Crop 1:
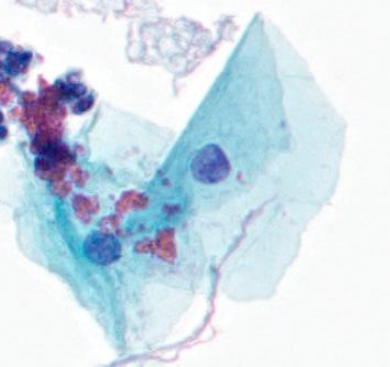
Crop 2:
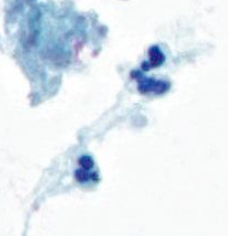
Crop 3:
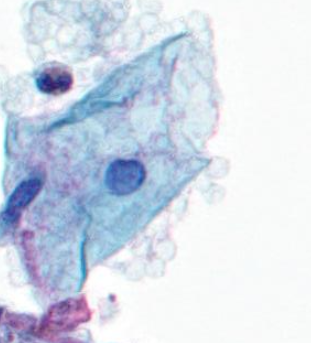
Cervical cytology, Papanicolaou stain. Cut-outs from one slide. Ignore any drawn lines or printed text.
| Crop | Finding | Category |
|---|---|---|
| 1 | intermediate squamous cell(s) | normal cellular component |
| 2 | polymorphonuclear neutrophil(s) | - |
| 3 | intermediate squamous cell(s) | normal cellular component |